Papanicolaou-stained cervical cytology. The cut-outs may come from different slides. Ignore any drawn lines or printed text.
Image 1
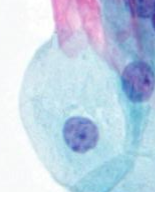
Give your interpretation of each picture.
Intermediate squamous cell(s). Category: normal cellular component.
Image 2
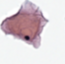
Read as superficial squamous cell(s).
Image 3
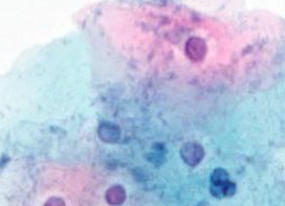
The finding here is superficial squamous cell(s).
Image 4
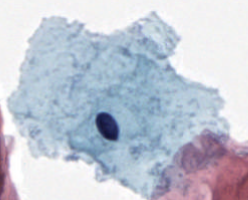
Intermediate squamous cell(s). Category: normal cellular component.
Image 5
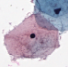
The finding here is superficial squamous cell(s).